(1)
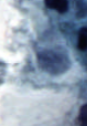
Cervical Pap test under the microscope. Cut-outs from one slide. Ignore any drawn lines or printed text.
Seen here: Trichomonas vaginalis (category: organism).
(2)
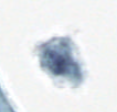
The finding here is Trichomonas vaginalis.
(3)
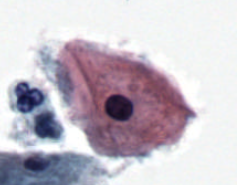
The finding here is superficial squamous cell(s).
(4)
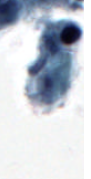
The finding here is Trichomonas vaginalis.